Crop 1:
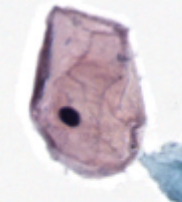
Gynecologic cytology (Pap test).
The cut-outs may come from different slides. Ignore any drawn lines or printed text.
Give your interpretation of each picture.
The finding here is superficial squamous cell(s).
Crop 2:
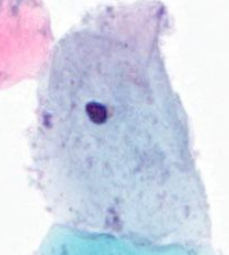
Superficial squamous cell(s). Category: normal cellular component.
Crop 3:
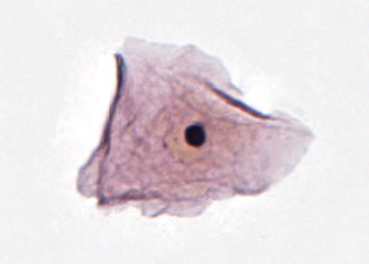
Superficial squamous cell(s).
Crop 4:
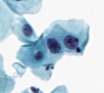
This shows low-grade squamous intraepithelial lesion (LSIL).
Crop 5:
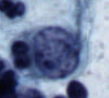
Read as ASC-H.
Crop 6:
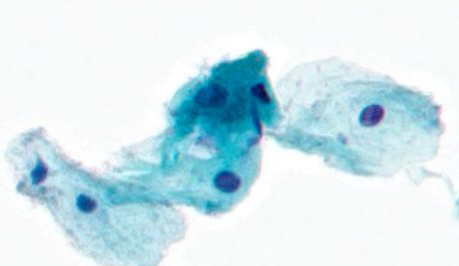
Read as intermediate squamous cell(s).
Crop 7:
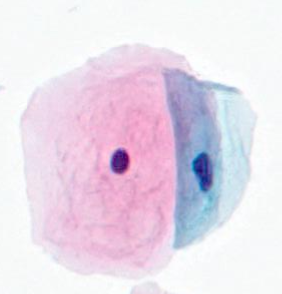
Read as superficial squamous cell(s).
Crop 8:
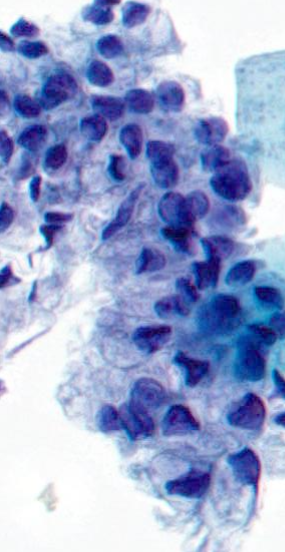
The finding here is endocervical glandular cell(s).